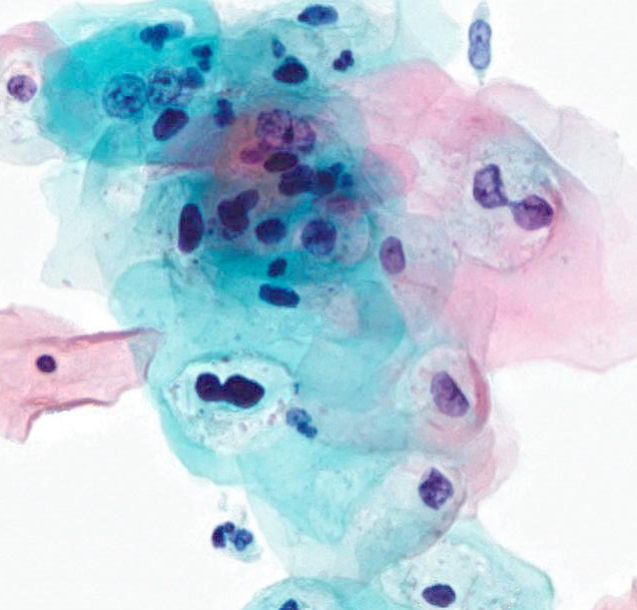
Cervical Pap test under the microscope.
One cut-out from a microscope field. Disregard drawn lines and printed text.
Interpretation: LSIL.